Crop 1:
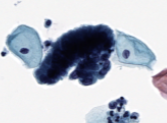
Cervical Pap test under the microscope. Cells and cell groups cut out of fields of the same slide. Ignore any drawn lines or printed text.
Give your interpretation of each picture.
Endocervical cell(s).
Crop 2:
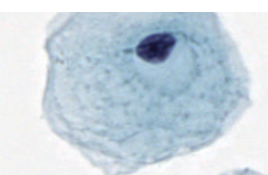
This shows intermediate squamous cell(s).
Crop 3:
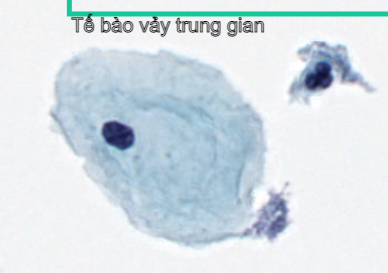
Read as intermediate squamous cell(s).